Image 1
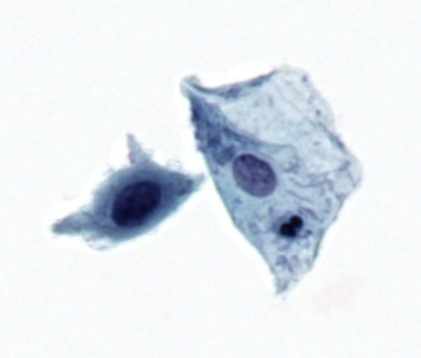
Pap test, light microscopy.
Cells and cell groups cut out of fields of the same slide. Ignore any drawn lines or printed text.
Read as squamous metaplasia.
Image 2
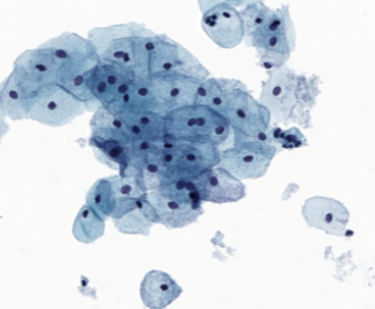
The finding here is intermediate squamous cell(s).
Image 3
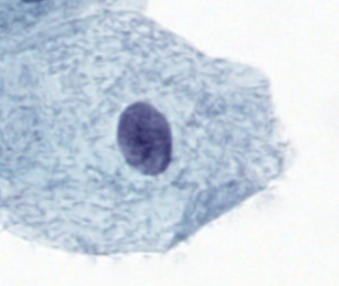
Shift in flora suggestive of bacterial vaginosis.
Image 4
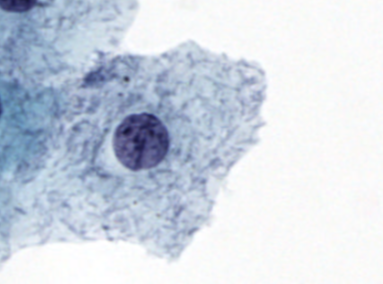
ASC-US.